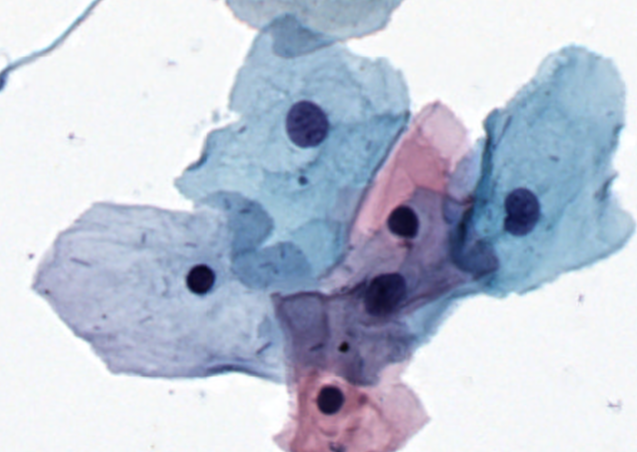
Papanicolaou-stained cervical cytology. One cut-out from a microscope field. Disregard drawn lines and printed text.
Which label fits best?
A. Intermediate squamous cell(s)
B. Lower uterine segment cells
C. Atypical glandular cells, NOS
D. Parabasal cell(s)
A. Intermediate squamous cell(s)